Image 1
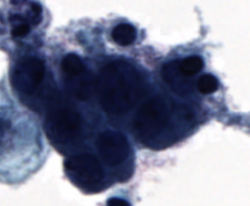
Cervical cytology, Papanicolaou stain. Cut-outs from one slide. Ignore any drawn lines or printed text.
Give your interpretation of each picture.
This shows HSIL.
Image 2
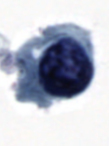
Seen here: HSIL (category: epithelial cell abnormality, squamous).
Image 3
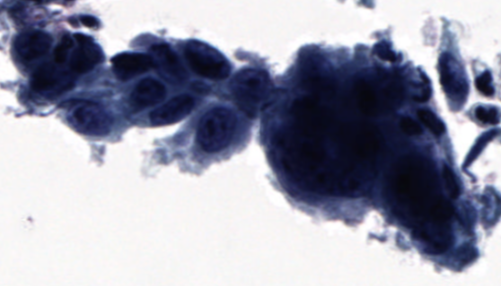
Interpretation: HSIL.
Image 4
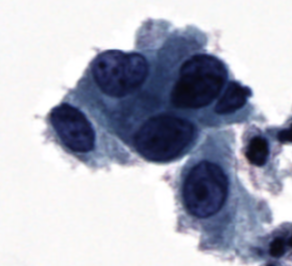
Interpretation: HSIL.
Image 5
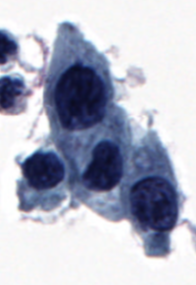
The finding here is HSIL.